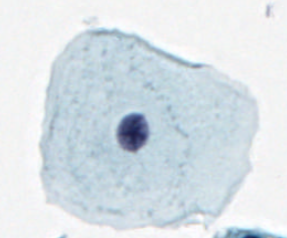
Gynecologic cytology (Pap test).
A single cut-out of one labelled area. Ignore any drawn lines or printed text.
This shows intermediate squamous cell(s).